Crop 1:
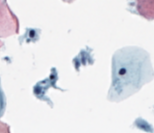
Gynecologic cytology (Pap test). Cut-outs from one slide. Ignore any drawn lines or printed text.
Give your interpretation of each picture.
Read as Trichomonas vaginalis.
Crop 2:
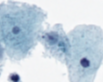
This shows Trichomonas vaginalis.
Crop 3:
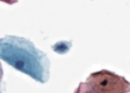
This shows Trichomonas vaginalis.
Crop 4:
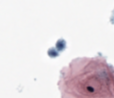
This shows Trichomonas vaginalis.
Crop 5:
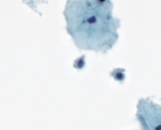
Seen here: Trichomonas vaginalis (category: organism).
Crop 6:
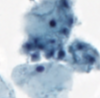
This shows Trichomonas vaginalis.